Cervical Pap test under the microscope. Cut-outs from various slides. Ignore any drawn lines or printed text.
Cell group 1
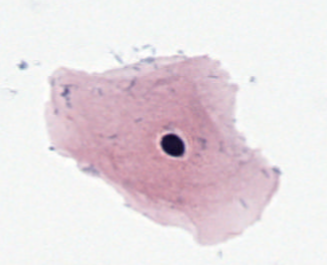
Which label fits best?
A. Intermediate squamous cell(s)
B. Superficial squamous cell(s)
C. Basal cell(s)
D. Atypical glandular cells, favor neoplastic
B. Superficial squamous cell(s)
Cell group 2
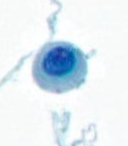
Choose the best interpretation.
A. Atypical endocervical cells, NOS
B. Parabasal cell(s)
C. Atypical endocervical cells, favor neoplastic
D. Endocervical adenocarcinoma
B. Parabasal cell(s)
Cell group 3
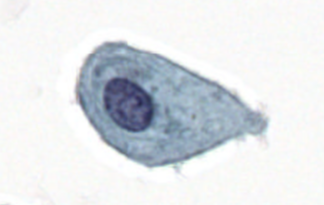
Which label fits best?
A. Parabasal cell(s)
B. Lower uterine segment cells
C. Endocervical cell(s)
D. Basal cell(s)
A. Parabasal cell(s)